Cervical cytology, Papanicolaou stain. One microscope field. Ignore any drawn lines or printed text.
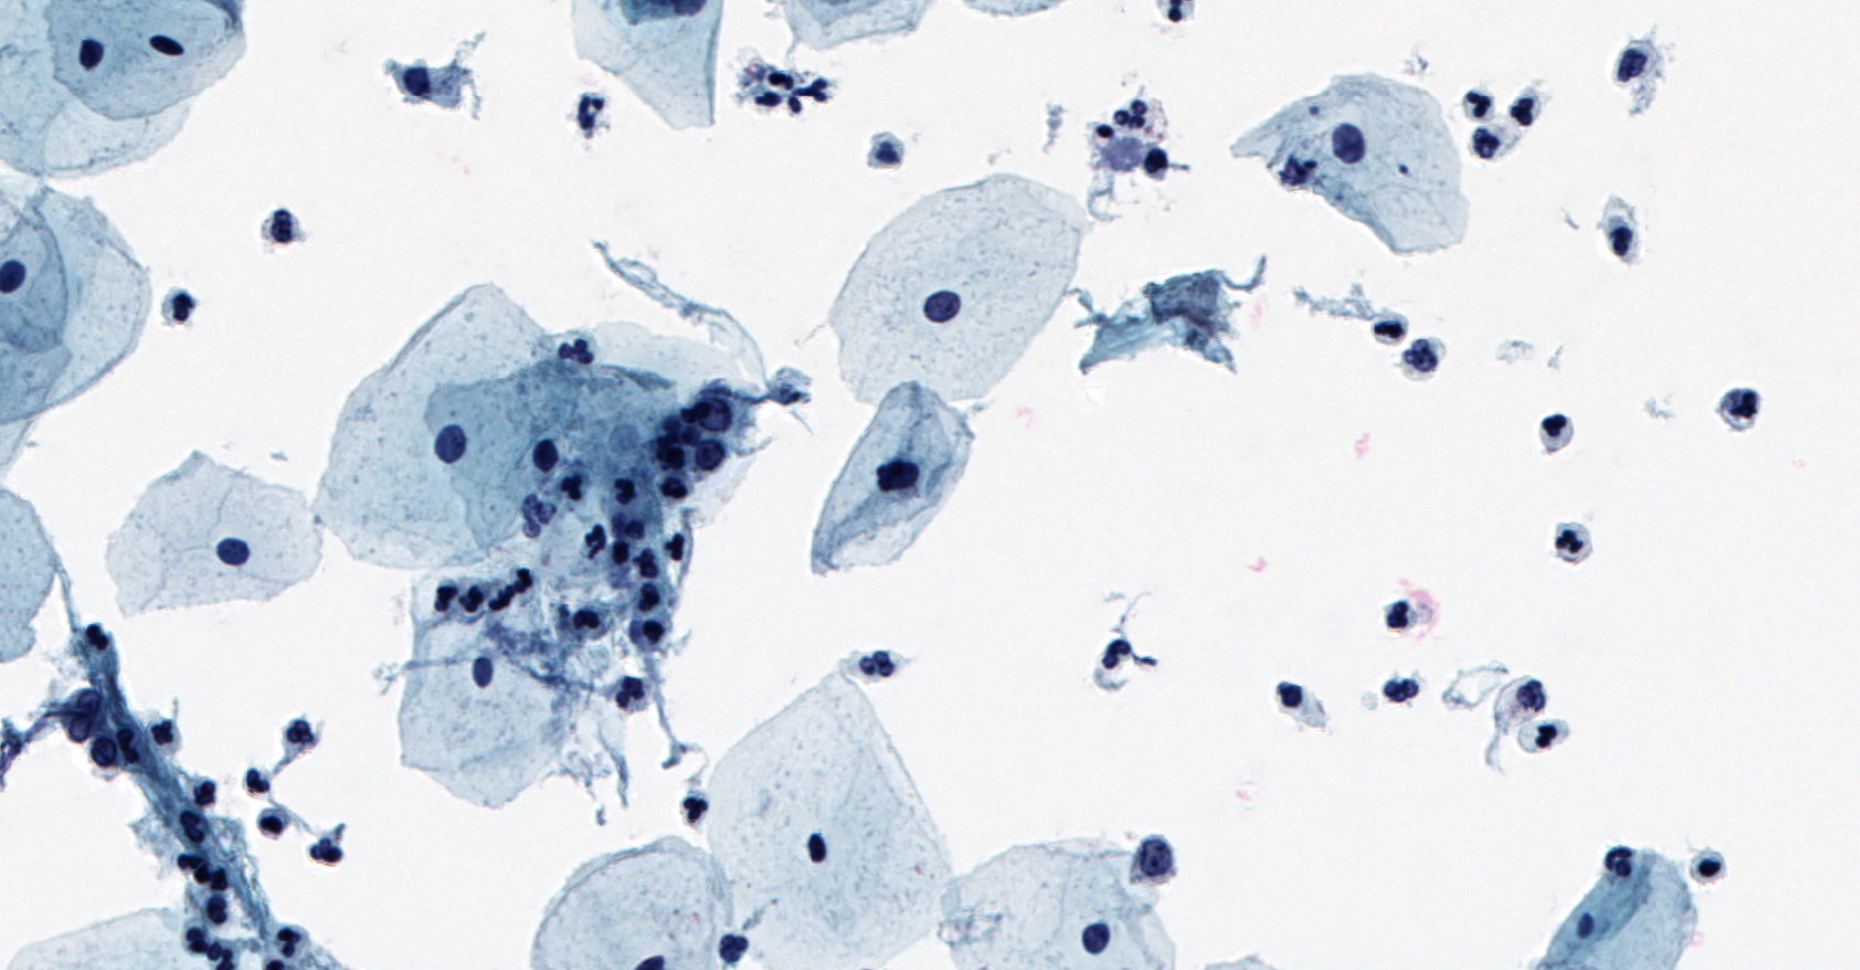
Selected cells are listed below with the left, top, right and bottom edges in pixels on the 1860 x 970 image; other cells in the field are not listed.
- left=4, top=10, right=301, bottom=174: superficial squamous cell(s)
- left=28, top=641, right=306, bottom=967: neutrophil(s)
- left=144, top=261, right=225, bottom=357: neutrophil(s)
- left=304, top=276, right=697, bottom=803: intermediate squamous cell(s)
- left=564, top=62, right=669, bottom=174: neutrophil(s)
- left=701, top=713, right=1217, bottom=965: superficial squamous cell(s)
- left=719, top=47, right=896, bottom=121: neutrophil(s)
- left=784, top=136, right=1112, bottom=593: intermediate squamous cell(s)
- left=819, top=628, right=962, bottom=687: neutrophil(s)
- left=1080, top=611, right=1171, bottom=698: neutrophil(s)
- left=1233, top=42, right=1469, bottom=311: intermediate squamous cell(s)
- left=1259, top=587, right=1471, bottom=766: neutrophil(s)
- left=1471, top=16, right=1768, bottom=281: neutrophil(s)
- left=1499, top=670, right=1613, bottom=768: neutrophil(s)
- left=1519, top=816, right=1796, bottom=970: superficial squamous cell(s)
- left=1521, top=359, right=1860, bottom=602: neutrophil(s)